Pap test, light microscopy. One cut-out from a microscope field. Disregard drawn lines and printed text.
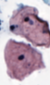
The finding here is superficial squamous cell(s).